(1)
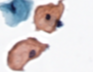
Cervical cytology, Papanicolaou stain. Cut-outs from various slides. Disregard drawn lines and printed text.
The finding here is superficial squamous cell(s).
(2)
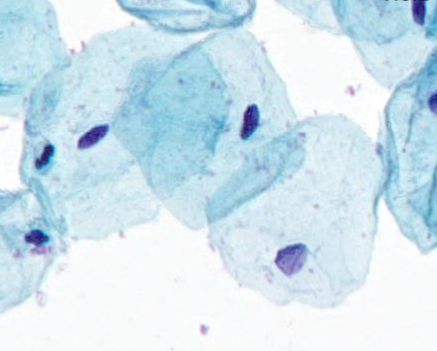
Seen here: intermediate squamous cell(s) (category: normal cellular component).
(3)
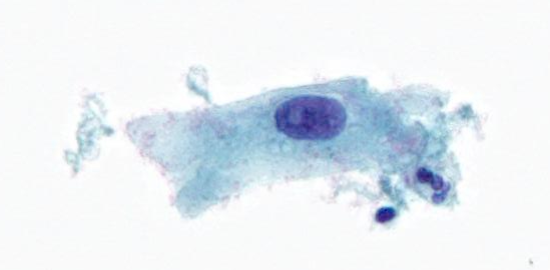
Seen here: ASC-US (category: epithelial cell abnormality, squamous).
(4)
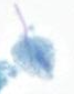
Seen here: Trichomonas vaginalis (category: organism).
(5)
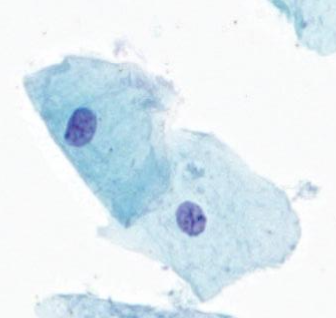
Read as intermediate squamous cell(s).
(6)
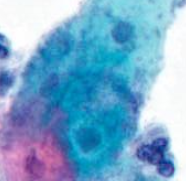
Shift in flora suggestive of bacterial vaginosis. Category: organism.
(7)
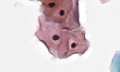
This shows superficial squamous cell(s).
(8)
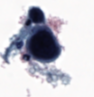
This shows cellular changes consistent with herpes simplex virus.